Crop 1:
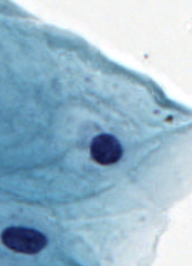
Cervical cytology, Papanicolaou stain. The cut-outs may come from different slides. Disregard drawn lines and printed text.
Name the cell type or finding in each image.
This shows intermediate squamous cell(s).
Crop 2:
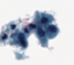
Squamous metaplasia. Category: non-neoplastic finding.
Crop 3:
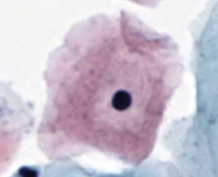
Superficial squamous cell(s).
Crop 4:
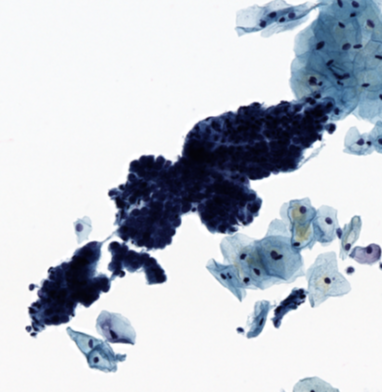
Interpretation: endocervical glandular cell(s).